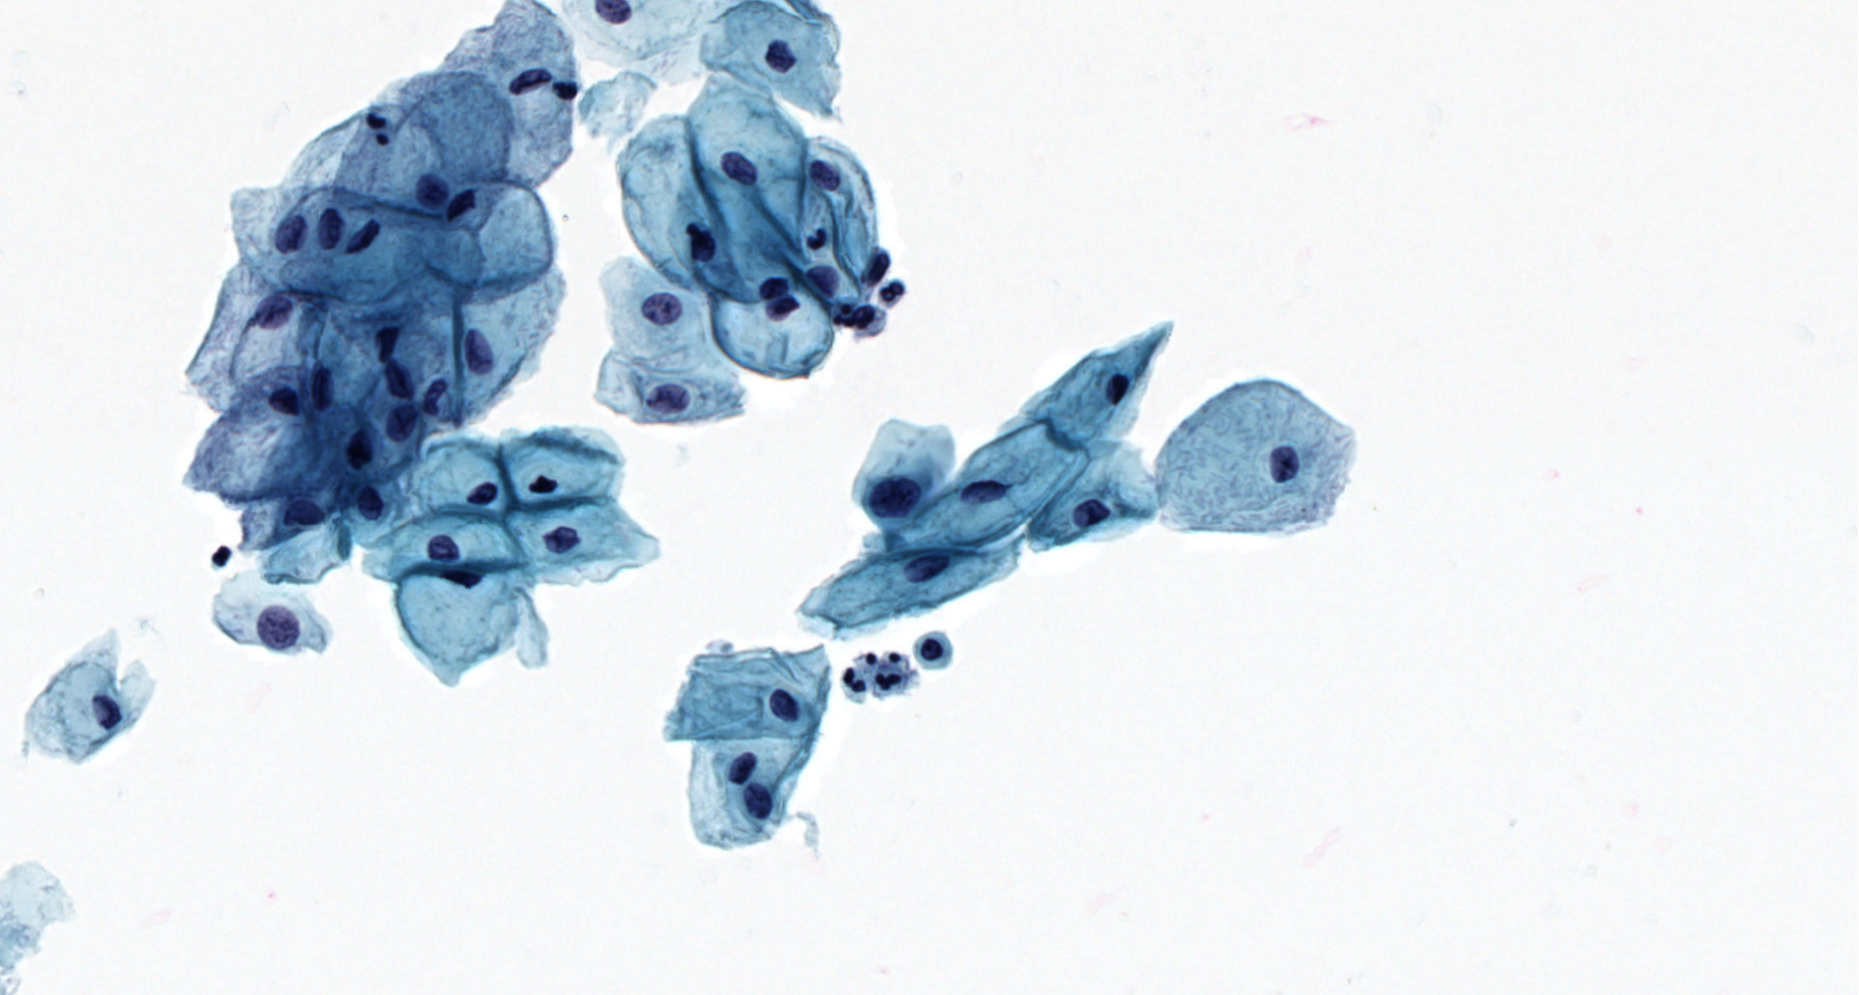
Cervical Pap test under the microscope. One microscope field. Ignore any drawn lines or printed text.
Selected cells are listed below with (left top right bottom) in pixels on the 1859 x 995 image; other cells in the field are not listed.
1. Intermediate squamous cell(s): (653 638 841 868)
2. Intermediate squamous cell(s): (788 309 1387 627)